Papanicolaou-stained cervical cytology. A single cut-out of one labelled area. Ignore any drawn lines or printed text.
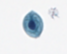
This shows parabasal cell(s).